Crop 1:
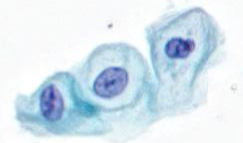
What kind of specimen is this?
Cervical cytology, Papanicolaou stain.
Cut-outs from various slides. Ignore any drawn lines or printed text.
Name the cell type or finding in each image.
The finding here is LSIL.
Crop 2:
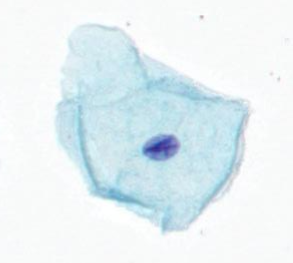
Intermediate squamous cell(s).
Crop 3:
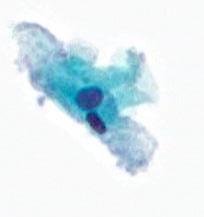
Seen here: shift in flora suggestive of bacterial vaginosis (category: organism).